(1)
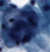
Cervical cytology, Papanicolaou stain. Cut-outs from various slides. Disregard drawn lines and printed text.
Read as Gardnerella vaginalis (shift in flora suggestive of bacterial vaginosis).
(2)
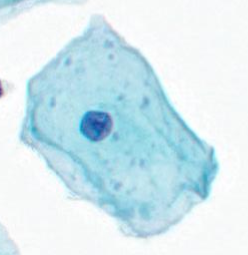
This shows intermediate squamous cell(s).
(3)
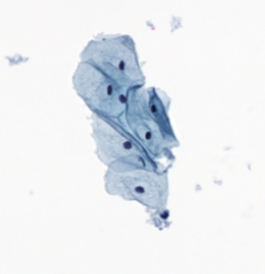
This shows superficial squamous cell(s).
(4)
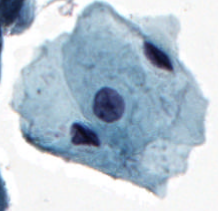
Intermediate squamous cell(s). Category: normal cellular component.
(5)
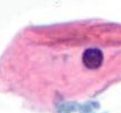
Superficial squamous cell(s). Category: normal cellular component.